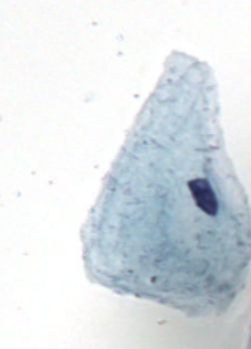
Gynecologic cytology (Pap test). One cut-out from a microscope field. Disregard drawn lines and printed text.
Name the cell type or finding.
The finding here is superficial squamous cell(s).